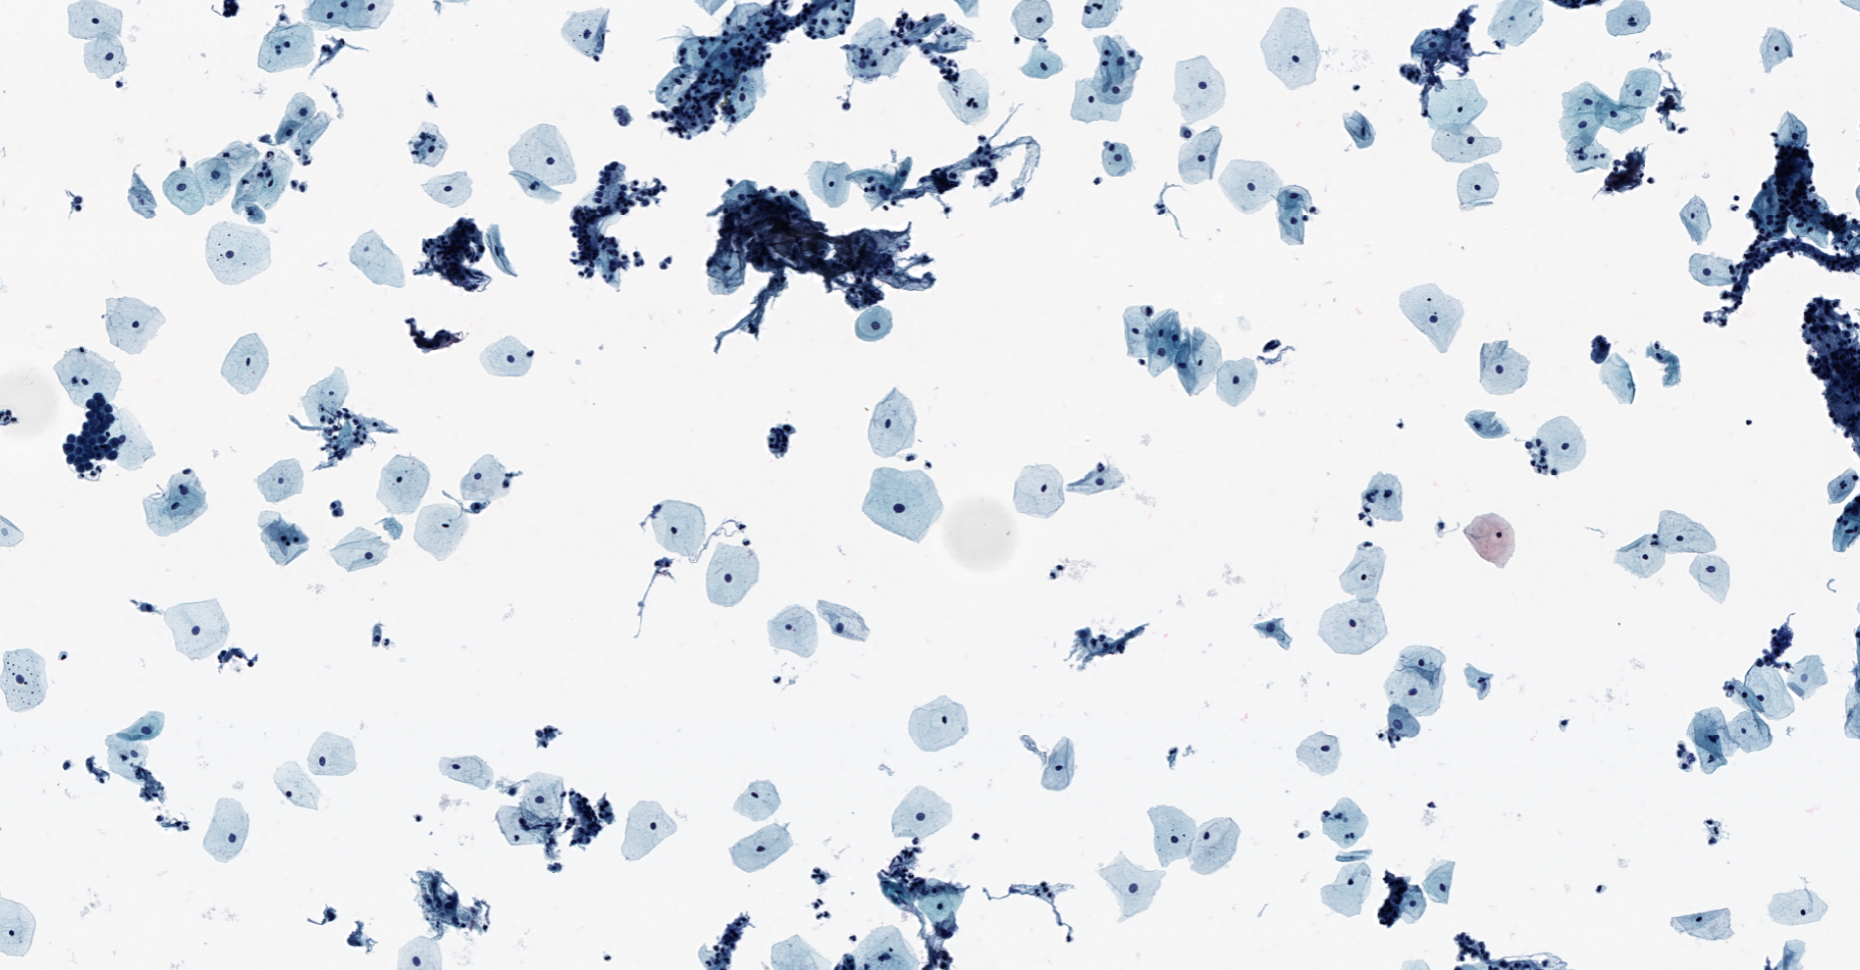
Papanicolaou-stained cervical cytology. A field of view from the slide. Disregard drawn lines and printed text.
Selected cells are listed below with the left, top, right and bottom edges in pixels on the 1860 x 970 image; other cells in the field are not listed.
Endocervical glandular cell(s) at left=568, top=165, right=686, bottom=290
Polymorphonuclear neutrophil(s) at left=1427, top=509, right=1461, bottom=546